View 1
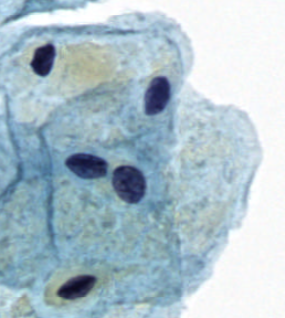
Pap test, light microscopy.
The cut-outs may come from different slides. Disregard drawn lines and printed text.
Finding: intermediate squamous cell(s)
Category: normal cellular component
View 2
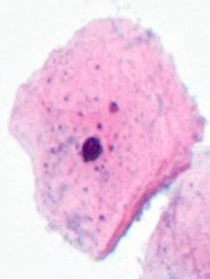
Finding: superficial squamous cell(s)
Category: normal cellular component
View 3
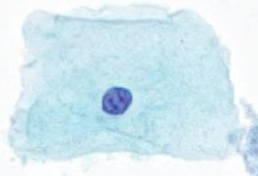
Finding: intermediate squamous cell(s)
Category: normal cellular component
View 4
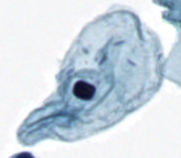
Finding: superficial squamous cell(s)
Category: normal cellular component
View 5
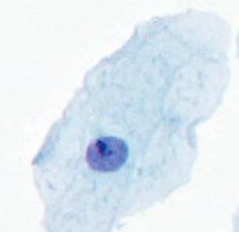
Finding: intermediate squamous cell(s)
Category: normal cellular component
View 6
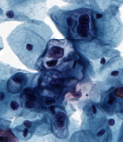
Finding: low-grade squamous intraepithelial lesion (LSIL)
Category: epithelial cell abnormality, squamous
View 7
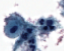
Finding: squamous metaplasia
Category: non-neoplastic finding
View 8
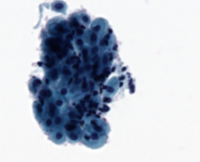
Finding: parabasal cell(s)
Category: normal cellular component